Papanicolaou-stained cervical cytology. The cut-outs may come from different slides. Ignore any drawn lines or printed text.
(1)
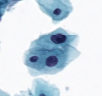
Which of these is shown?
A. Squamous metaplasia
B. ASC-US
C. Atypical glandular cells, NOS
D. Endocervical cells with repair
B. ASC-US
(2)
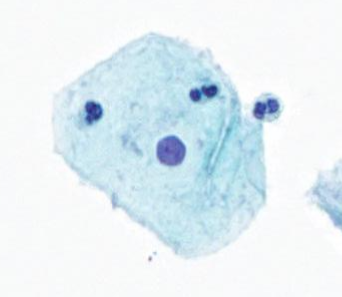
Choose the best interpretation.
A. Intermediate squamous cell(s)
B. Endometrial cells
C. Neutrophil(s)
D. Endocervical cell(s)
A. Intermediate squamous cell(s)
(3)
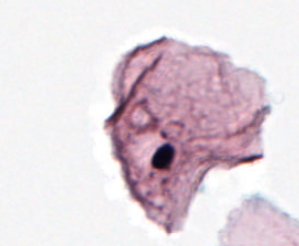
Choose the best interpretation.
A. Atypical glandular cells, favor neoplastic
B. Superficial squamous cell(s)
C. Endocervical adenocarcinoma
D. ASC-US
B. Superficial squamous cell(s)